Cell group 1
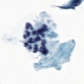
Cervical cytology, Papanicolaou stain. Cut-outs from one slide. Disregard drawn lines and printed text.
This shows neutrophil(s).
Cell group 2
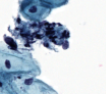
Read as neutrophil(s).
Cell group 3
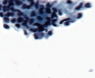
Read as neutrophil(s).
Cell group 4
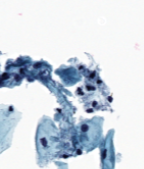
Interpretation: neutrophil(s).
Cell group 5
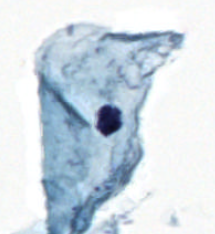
The finding here is superficial squamous cell(s).
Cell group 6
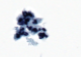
Read as neutrophil(s).
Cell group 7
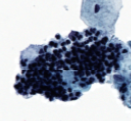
Interpretation: neutrophil(s).
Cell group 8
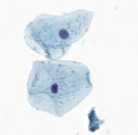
Read as intermediate squamous cell(s).